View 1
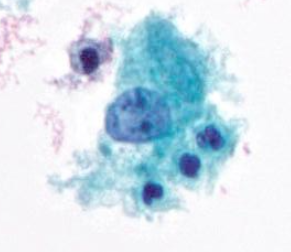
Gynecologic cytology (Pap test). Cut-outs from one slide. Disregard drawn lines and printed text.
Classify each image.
Seen here: LSIL (category: epithelial cell abnormality, squamous).
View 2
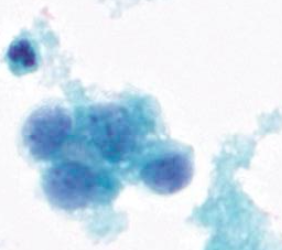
Seen here: endocervical adenocarcinoma (category: epithelial cell abnormality, glandular).
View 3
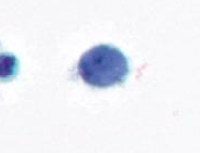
Atypical endocervical cells, NOS.
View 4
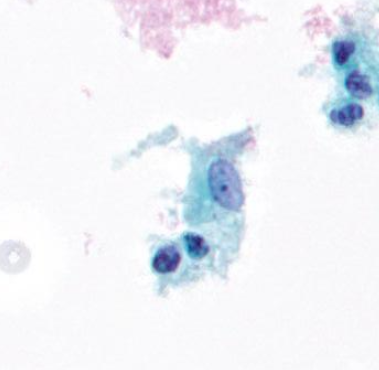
ASC-H. Category: epithelial cell abnormality, squamous.